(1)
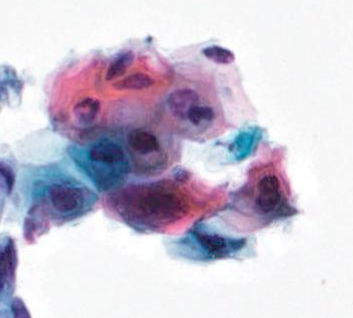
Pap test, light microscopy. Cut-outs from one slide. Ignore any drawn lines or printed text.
Read as ASC-US.
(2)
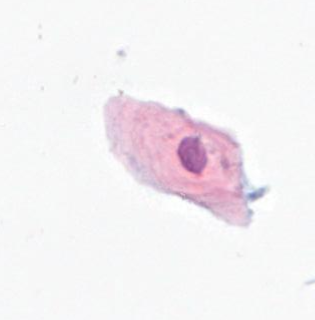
Read as superficial squamous cell(s).